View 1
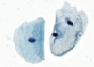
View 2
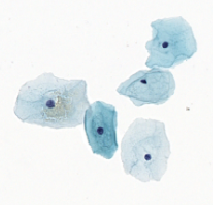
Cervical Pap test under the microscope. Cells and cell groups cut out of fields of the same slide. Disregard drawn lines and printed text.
View 1: intermediate squamous cell(s)
View 2: superficial squamous cell(s)